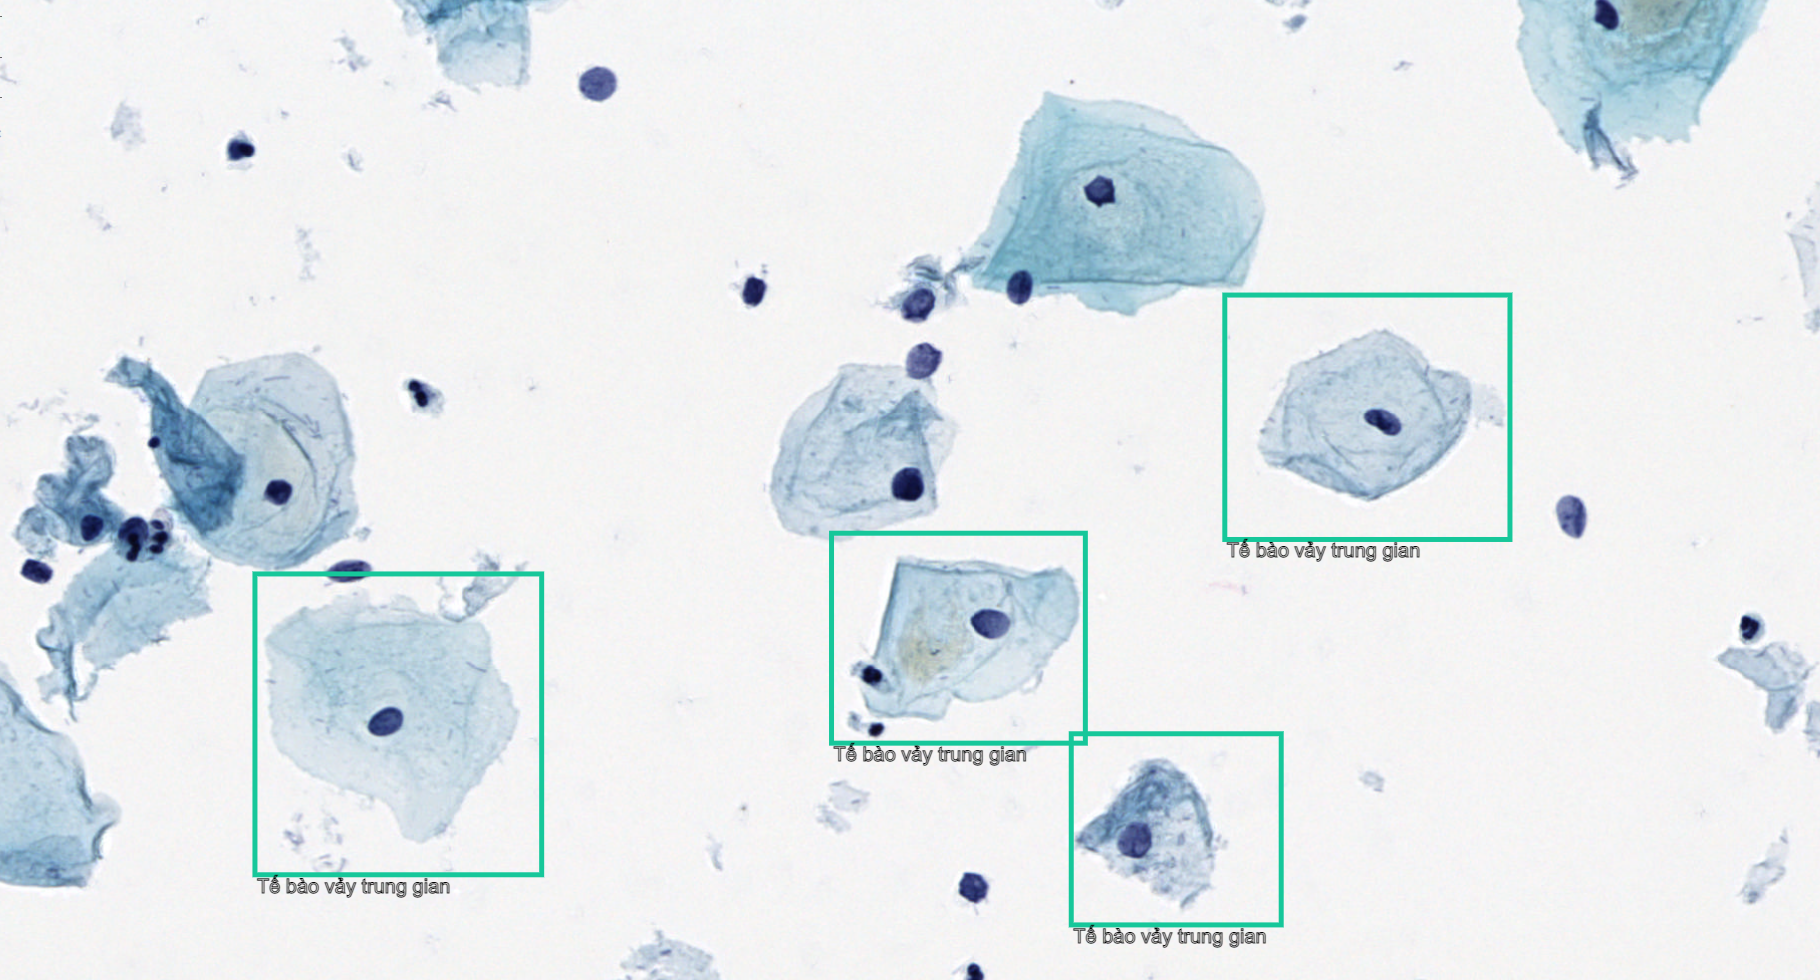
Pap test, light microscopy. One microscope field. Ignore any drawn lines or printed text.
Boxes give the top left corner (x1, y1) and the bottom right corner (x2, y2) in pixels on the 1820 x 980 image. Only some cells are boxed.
- x1=134, y1=323, x2=399, y2=588: superficial squamous cell(s)
- x1=531, y1=18, x2=662, y2=137: lymphocyte(s)
- x1=567, y1=40, x2=654, y2=126: lymphocyte(s)
- x1=725, y1=336, x2=1020, y2=558: intermediate squamous cell(s)
- x1=819, y1=539, x2=1090, y2=759: intermediate squamous cell(s)
- x1=891, y1=326, x2=968, y2=403: lymphocyte(s)
- x1=926, y1=847, x2=1029, y2=942: lymphocyte(s)
- x1=935, y1=861, x2=1015, y2=919: lymphocyte(s)
- x1=938, y1=52, x2=1281, y2=351: intermediate squamous cell(s)
- x1=1056, y1=718, x2=1266, y2=958: squamous metaplasia
- x1=1071, y1=734, x2=1281, y2=925: intermediate squamous cell(s)
- x1=1225, y1=295, x2=1510, y2=539: intermediate squamous cell(s)
- x1=1519, y1=471, x2=1612, y2=577: lymphocyte(s)
- x1=1537, y1=475, x2=1613, y2=566: lymphocyte(s)